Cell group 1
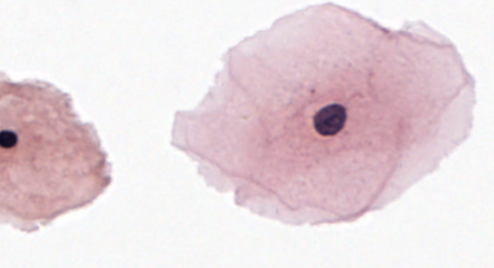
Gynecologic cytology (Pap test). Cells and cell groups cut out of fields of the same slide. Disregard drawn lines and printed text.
Finding: superficial squamous cell(s)
Category: normal cellular component
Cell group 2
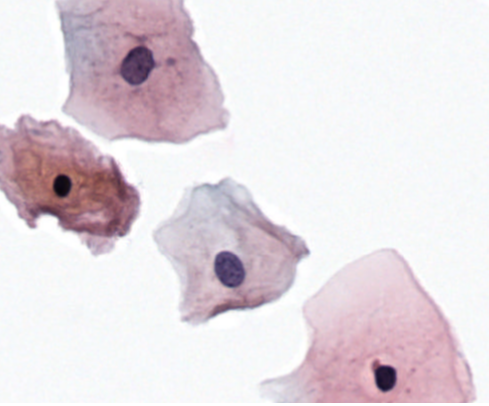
Finding: superficial squamous cell(s)
Category: normal cellular component
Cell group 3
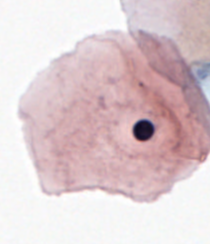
Finding: superficial squamous cell(s)
Category: normal cellular component